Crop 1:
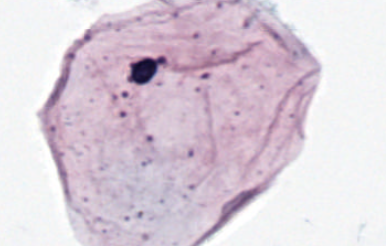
Papanicolaou-stained cervical cytology.
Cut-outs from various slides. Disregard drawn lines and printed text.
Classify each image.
This shows superficial squamous cell(s).
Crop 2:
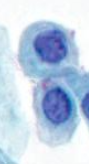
Interpretation: atypical squamous cells, cannot exclude HSIL (ASC-H).